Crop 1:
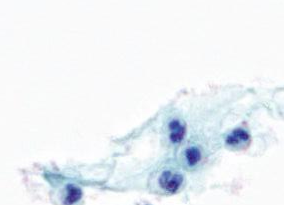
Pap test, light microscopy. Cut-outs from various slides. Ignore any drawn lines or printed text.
{"finding": "neutrophil(s)"}
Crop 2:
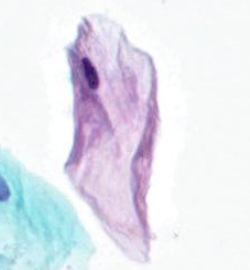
{"finding": "superficial squamous cell(s)", "category": "normal cellular component"}
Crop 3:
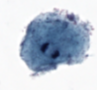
{"finding": "Gardnerella vaginalis", "category": "organism"}
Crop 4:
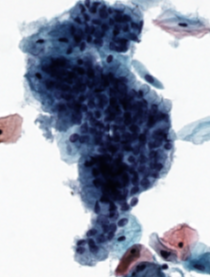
{"finding": "endocervical cell(s)", "category": "normal cellular component"}
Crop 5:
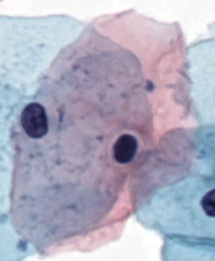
{"finding": "superficial squamous cell(s)", "category": "normal cellular component"}
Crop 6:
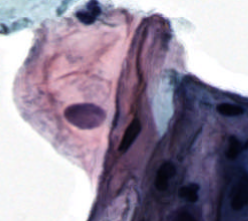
{"finding": "superficial squamous cell(s)", "category": "normal cellular component"}
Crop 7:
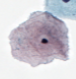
{"finding": "superficial squamous cell(s)", "category": "normal cellular component"}
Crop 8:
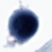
{"finding": "LSIL", "category": "epithelial cell abnormality, squamous"}